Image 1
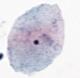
Papanicolaou-stained cervical cytology.
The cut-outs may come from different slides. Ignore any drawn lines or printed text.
{"finding": "Gardnerella vaginalis", "category": "organism"}
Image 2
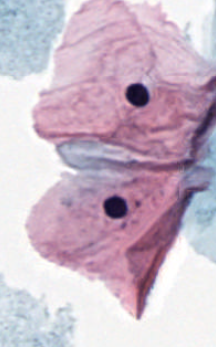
{"finding": "superficial squamous cell(s)", "category": "normal cellular component"}
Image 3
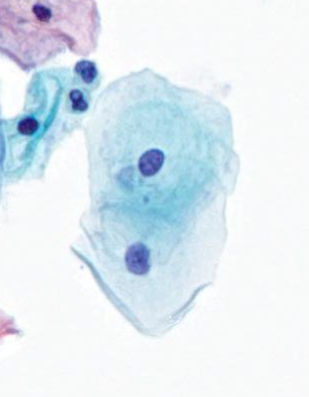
{"finding": "intermediate squamous cell(s)", "category": "normal cellular component"}
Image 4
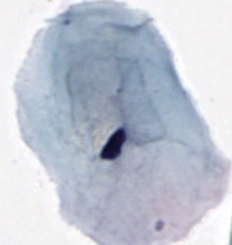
{"finding": "superficial squamous cell(s)", "category": "normal cellular component"}
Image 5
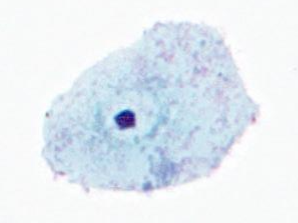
{"finding": "superficial squamous cell(s)", "category": "normal cellular component"}
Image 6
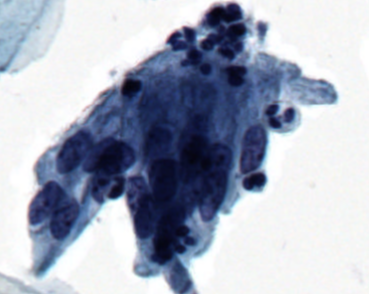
{"finding": "atypical glandular cells, favor neoplastic", "category": "epithelial cell abnormality, glandular"}